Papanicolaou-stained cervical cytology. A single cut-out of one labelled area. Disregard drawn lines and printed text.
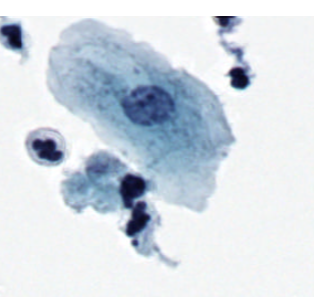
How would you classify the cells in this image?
Intermediate squamous cell(s).